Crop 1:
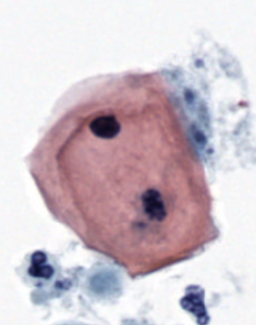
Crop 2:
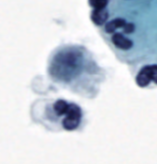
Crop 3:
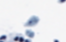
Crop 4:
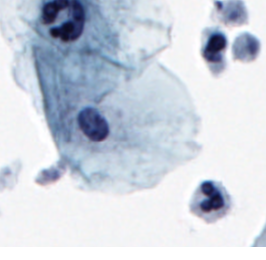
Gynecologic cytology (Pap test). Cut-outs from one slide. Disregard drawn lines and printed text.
Crop 1: superficial squamous cell(s)
Crop 2: Trichomonas vaginalis
Crop 3: Trichomonas vaginalis
Crop 4: intermediate squamous cell(s)